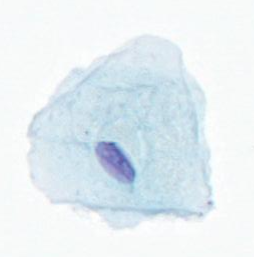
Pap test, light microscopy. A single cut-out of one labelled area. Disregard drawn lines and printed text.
Read as intermediate squamous cell(s).